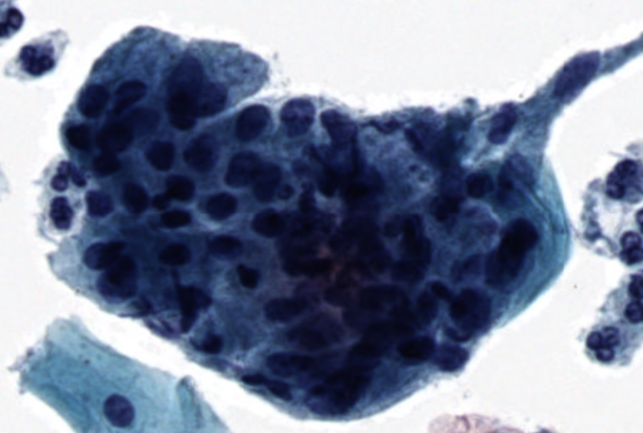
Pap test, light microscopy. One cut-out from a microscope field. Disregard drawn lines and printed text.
Endocervical cell(s). Category: normal cellular component.